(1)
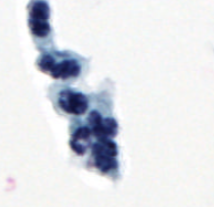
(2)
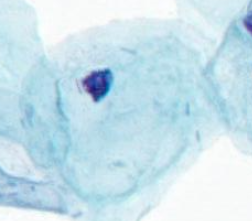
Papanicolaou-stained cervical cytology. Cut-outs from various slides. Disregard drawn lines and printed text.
{"image_1": "neutrophil(s)", "image_2": "superficial squamous cell(s)"}